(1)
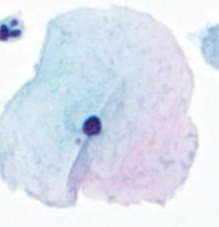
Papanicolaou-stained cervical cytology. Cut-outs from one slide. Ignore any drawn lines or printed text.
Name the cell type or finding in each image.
Superficial squamous cell(s). Category: normal cellular component.
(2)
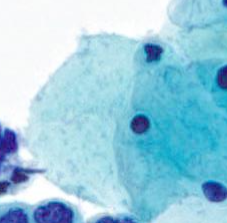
Read as superficial squamous cell(s).
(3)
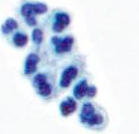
Interpretation: neutrophil(s).
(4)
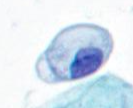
This shows ASC-US.
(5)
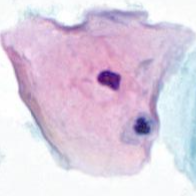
The finding here is superficial squamous cell(s).